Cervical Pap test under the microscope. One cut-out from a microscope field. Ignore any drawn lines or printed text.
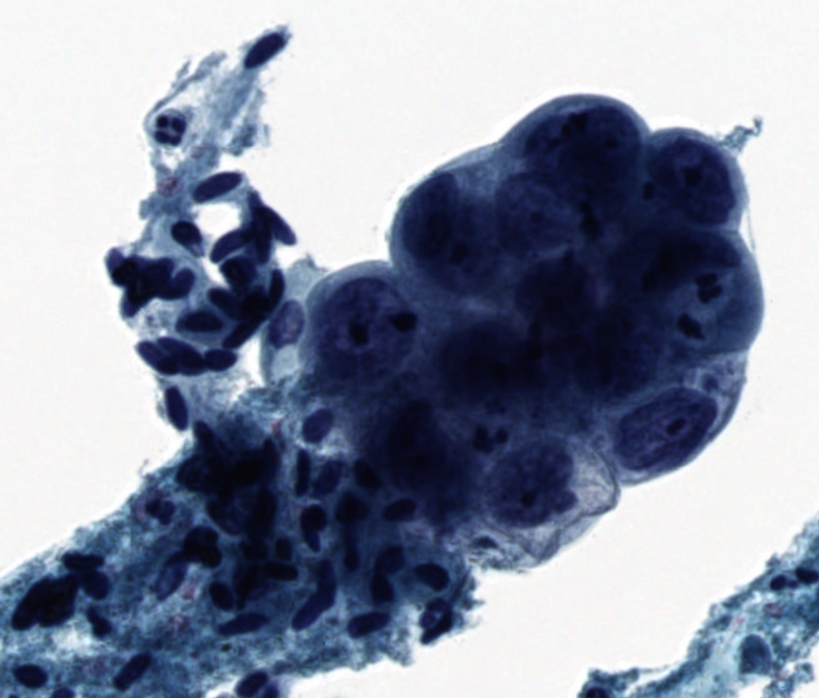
{"finding": "adenocarcinoma, NOS", "category": "epithelial cell abnormality, glandular"}